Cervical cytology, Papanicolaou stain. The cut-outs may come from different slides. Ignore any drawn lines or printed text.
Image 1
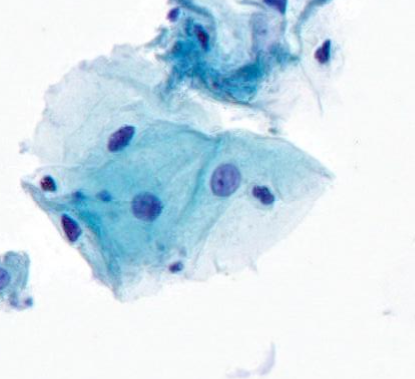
Finding: intermediate squamous cell(s)
Category: normal cellular component
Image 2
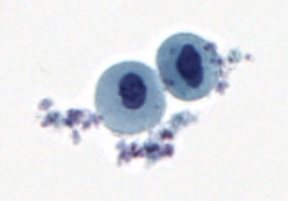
Finding: ASC-H
Category: epithelial cell abnormality, squamous
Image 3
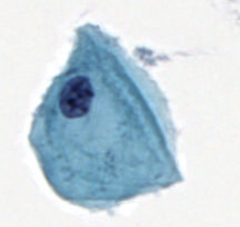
Finding: intermediate squamous cell(s)
Category: normal cellular component